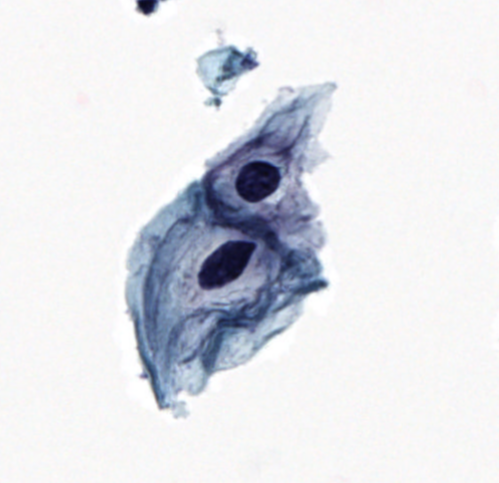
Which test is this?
Papanicolaou-stained cervical cytology.
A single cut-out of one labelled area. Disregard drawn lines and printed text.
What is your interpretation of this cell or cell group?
Interpretation: low-grade squamous intraepithelial lesion (LSIL).